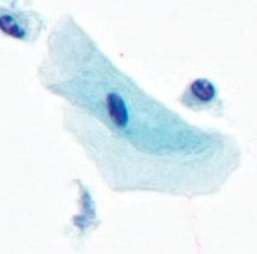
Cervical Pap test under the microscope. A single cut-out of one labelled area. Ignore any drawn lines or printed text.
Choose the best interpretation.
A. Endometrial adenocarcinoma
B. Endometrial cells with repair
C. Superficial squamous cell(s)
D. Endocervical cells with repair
C. Superficial squamous cell(s)